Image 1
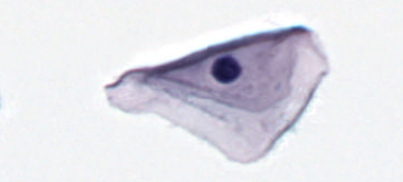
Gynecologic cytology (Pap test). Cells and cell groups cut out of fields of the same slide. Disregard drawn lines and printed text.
Read as superficial squamous cell(s).
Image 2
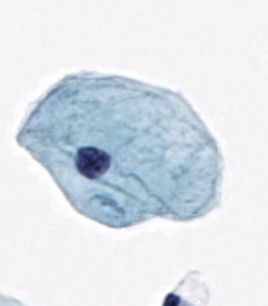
This shows intermediate squamous cell(s).
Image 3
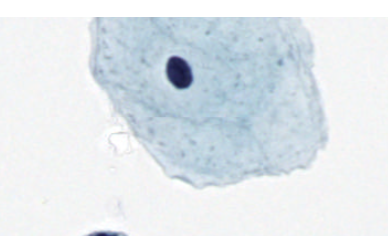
This shows superficial squamous cell(s).
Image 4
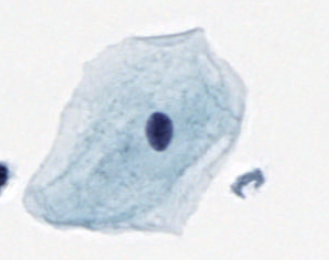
Read as intermediate squamous cell(s).
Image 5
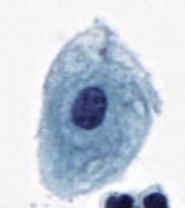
Read as intermediate squamous cell(s).